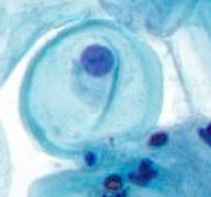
Cervical Pap test under the microscope.
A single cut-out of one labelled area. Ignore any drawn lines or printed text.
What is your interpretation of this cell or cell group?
This shows intermediate squamous cell(s).